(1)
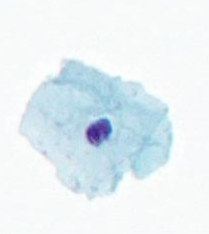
Papanicolaou-stained cervical cytology.
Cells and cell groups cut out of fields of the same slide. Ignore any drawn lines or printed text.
{"finding": "intermediate squamous cell(s)", "category": "normal cellular component"}
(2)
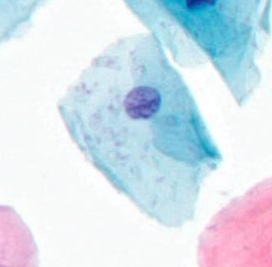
{"finding": "intermediate squamous cell(s)", "category": "normal cellular component"}
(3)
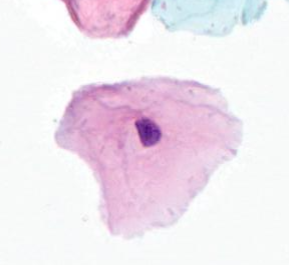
{"finding": "superficial squamous cell(s)", "category": "normal cellular component"}
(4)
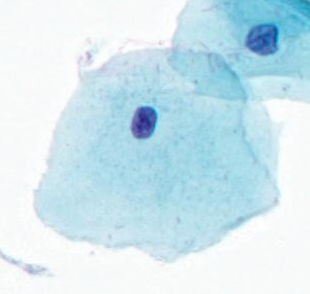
{"finding": "intermediate squamous cell(s)", "category": "normal cellular component"}
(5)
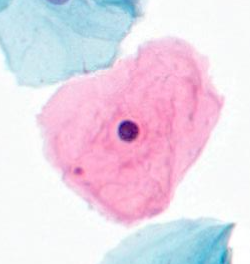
{"finding": "superficial squamous cell(s)", "category": "normal cellular component"}
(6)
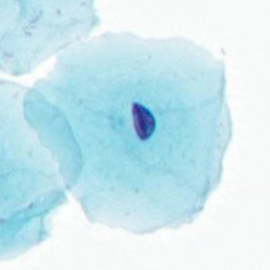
{"finding": "intermediate squamous cell(s)", "category": "normal cellular component"}
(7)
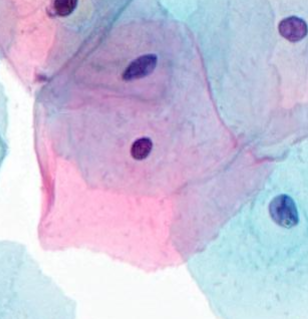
{"finding": "superficial squamous cell(s)", "category": "normal cellular component"}
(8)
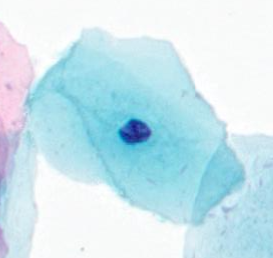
{"finding": "intermediate squamous cell(s)", "category": "normal cellular component"}